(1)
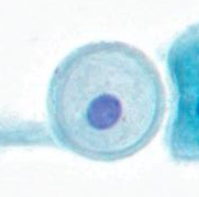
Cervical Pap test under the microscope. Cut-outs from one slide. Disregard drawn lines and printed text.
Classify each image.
Read as parabasal cell(s).
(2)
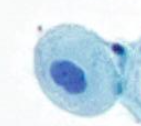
The finding here is squamous metaplasia.
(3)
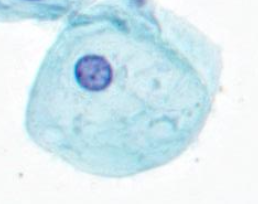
Intermediate squamous cell(s).